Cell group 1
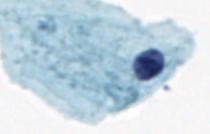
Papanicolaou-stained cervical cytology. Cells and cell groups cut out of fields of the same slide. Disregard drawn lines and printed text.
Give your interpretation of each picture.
Intermediate squamous cell(s).
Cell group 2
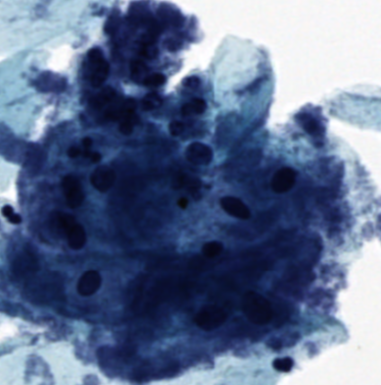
Seen here: Gardnerella vaginalis (category: organism).
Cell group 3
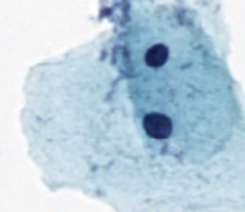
Interpretation: superficial squamous cell(s).
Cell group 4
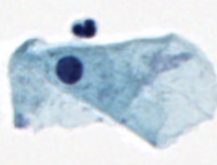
Seen here: superficial squamous cell(s) (category: normal cellular component).
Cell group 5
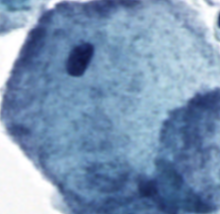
Gardnerella vaginalis. Category: organism.
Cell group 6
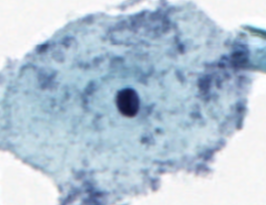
Read as Gardnerella vaginalis.
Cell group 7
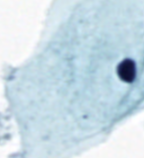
Superficial squamous cell(s).
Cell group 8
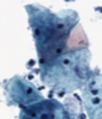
Gardnerella vaginalis. Category: organism.